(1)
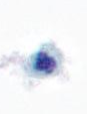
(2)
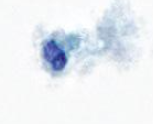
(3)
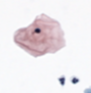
Papanicolaou-stained cervical cytology.
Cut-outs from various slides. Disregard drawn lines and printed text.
Image 1: polymorphonuclear neutrophil(s)
Image 2: polymorphonuclear neutrophil(s)
Image 3: superficial squamous cell(s)